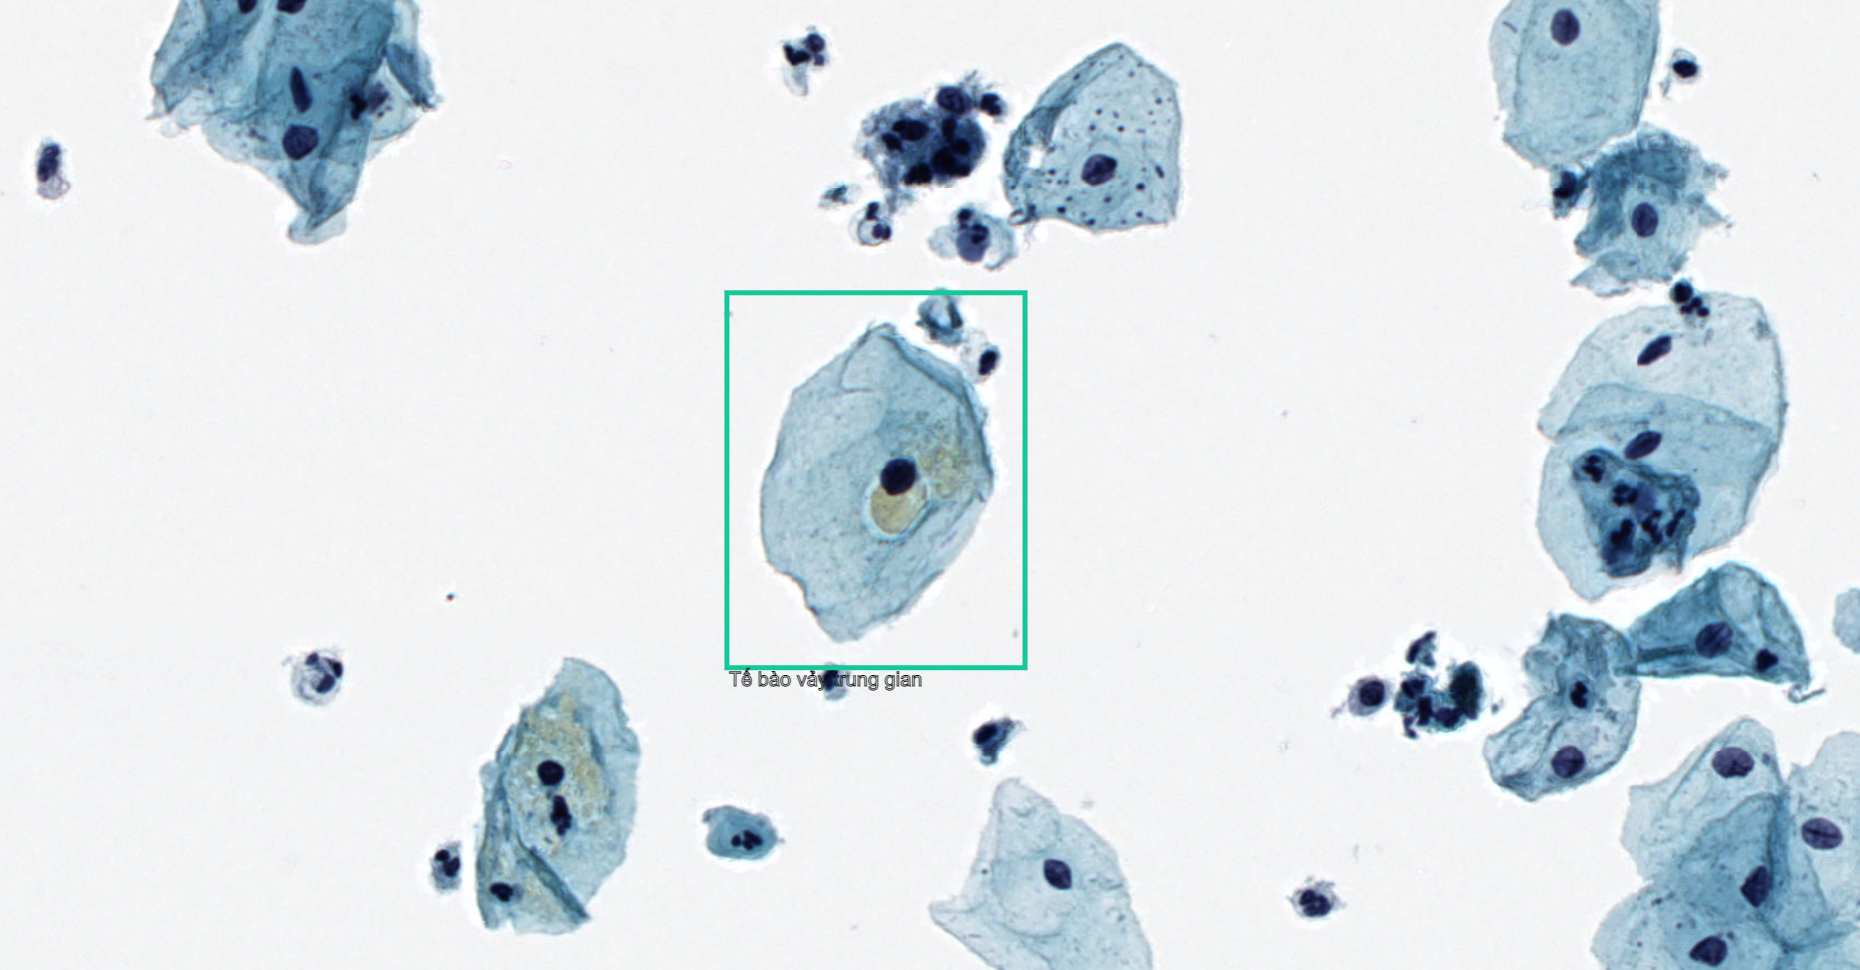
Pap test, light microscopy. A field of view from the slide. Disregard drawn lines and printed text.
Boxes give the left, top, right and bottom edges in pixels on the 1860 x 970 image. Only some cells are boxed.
1. Intermediate squamous cell(s): left=103, top=0, right=495, bottom=305
2. Intermediate squamous cell(s): left=441, top=642, right=669, bottom=943
3. Intermediate squamous cell(s): left=727, top=293, right=1025, bottom=668
4. Intermediate squamous cell(s): left=890, top=754, right=1166, bottom=967
5. Intermediate squamous cell(s): left=1002, top=22, right=1236, bottom=277
6. Intermediate squamous cell(s): left=1471, top=551, right=1860, bottom=970
7. Intermediate squamous cell(s): left=1494, top=257, right=1795, bottom=582